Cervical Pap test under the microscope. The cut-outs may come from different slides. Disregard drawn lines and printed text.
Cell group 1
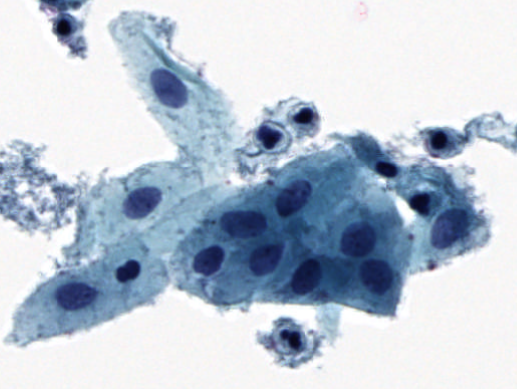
The finding here is parabasal cell(s).
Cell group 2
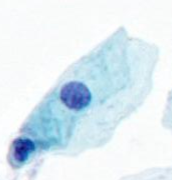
The finding here is intermediate squamous cell(s).
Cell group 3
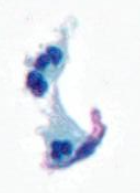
Read as polymorphonuclear neutrophil(s).
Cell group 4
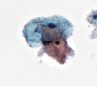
Interpretation: superficial squamous cell(s).
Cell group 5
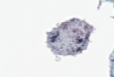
Seen here: superficial squamous cell(s) (category: normal cellular component).
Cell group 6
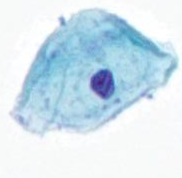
Interpretation: intermediate squamous cell(s).
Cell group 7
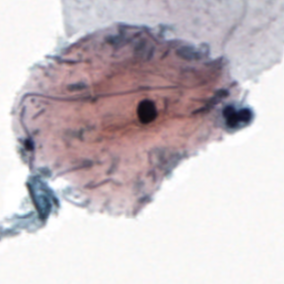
Interpretation: superficial squamous cell(s).
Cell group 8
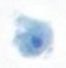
Trichomonas vaginalis.